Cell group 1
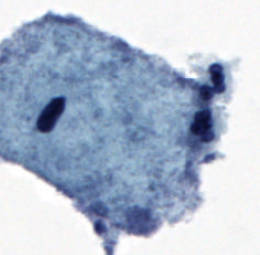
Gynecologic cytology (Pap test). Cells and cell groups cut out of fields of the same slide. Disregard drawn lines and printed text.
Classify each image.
The finding here is shift in flora suggestive of bacterial vaginosis.
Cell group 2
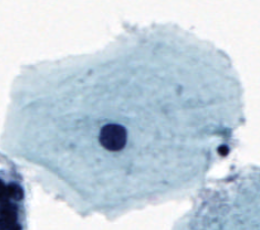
Read as intermediate squamous cell(s).
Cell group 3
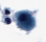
Histiocyte(s).